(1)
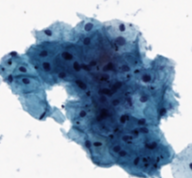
Cervical cytology, Papanicolaou stain.
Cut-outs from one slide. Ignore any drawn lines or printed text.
Squamous cell(s) with repair.
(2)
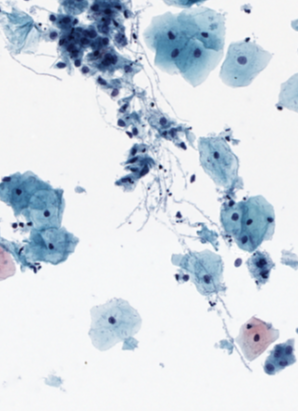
Read as Candida spp.
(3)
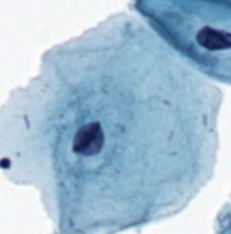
Intermediate squamous cell(s). Category: normal cellular component.
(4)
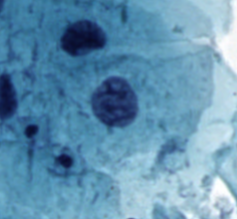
The finding here is intermediate squamous cell(s).
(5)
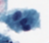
Endocervical glandular cell(s). Category: normal cellular component.